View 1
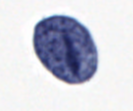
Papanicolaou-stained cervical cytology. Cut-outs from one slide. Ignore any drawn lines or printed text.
Finding: endometrial cells
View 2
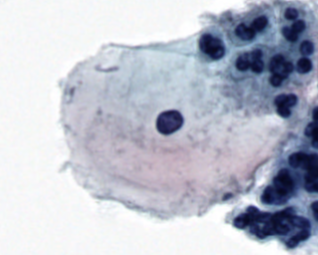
Finding: intermediate squamous cell(s)
Category: normal cellular component
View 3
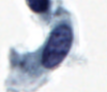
Finding: squamous metaplasia
Category: non-neoplastic finding